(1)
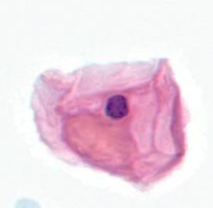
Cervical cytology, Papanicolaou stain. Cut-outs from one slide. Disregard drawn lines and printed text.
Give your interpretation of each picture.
Superficial squamous cell(s). Category: normal cellular component.
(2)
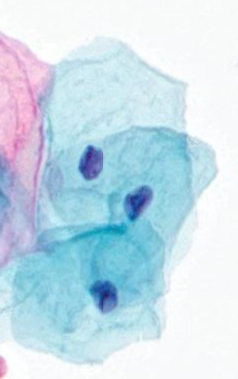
Seen here: intermediate squamous cell(s) (category: normal cellular component).
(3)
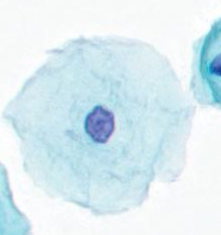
Seen here: intermediate squamous cell(s) (category: normal cellular component).
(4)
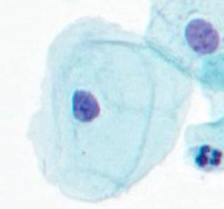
Intermediate squamous cell(s).
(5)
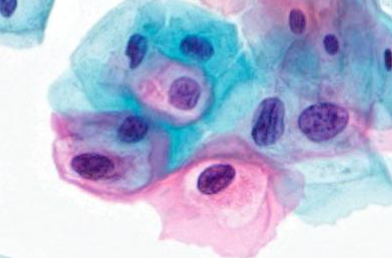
Interpretation: low-grade squamous intraepithelial lesion (LSIL).